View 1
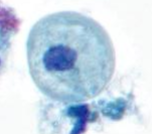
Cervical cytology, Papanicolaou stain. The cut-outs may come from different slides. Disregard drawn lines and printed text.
This shows squamous metaplasia.
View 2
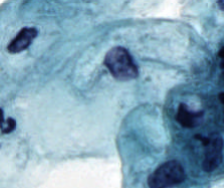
The finding here is intermediate squamous cell(s).
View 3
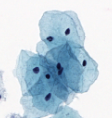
Superficial squamous cell(s).
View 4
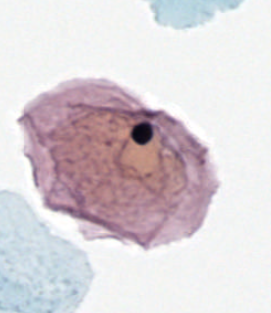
Interpretation: superficial squamous cell(s).
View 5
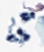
Interpretation: neutrophil(s).
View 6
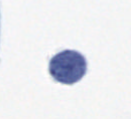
This shows lymphocyte(s).